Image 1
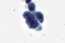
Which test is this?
Gynecologic cytology (Pap test).
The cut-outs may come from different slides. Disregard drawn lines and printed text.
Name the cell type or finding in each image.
Atypical glandular cells, favor neoplastic (AGC-FN).
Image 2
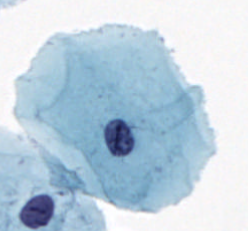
The finding here is intermediate squamous cell(s).
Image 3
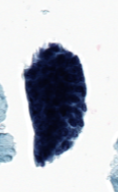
This shows atypical glandular cells, favor neoplastic (AGC-FN).
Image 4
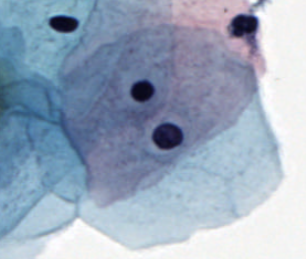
Intermediate squamous cell(s).
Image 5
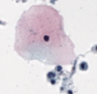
Superficial squamous cell(s). Category: normal cellular component.